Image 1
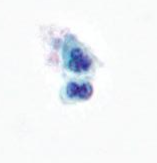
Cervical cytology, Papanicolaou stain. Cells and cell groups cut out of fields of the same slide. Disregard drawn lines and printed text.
Interpretation: neutrophil(s).
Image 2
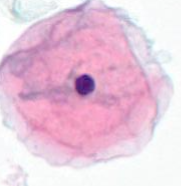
This shows superficial squamous cell(s).
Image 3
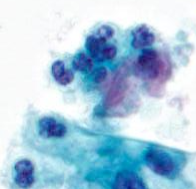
Interpretation: neutrophil(s).
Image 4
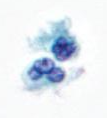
Neutrophil(s).
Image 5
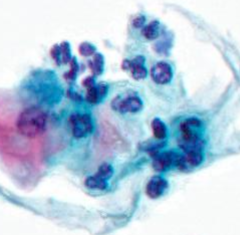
Read as neutrophil(s).